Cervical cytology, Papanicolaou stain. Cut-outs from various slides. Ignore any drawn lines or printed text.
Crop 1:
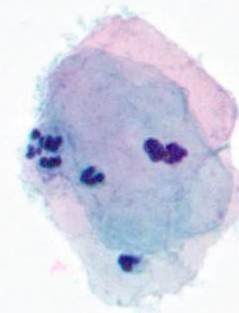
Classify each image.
Superficial squamous cell(s). Category: normal cellular component.
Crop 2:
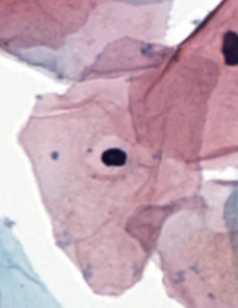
Interpretation: superficial squamous cell(s).